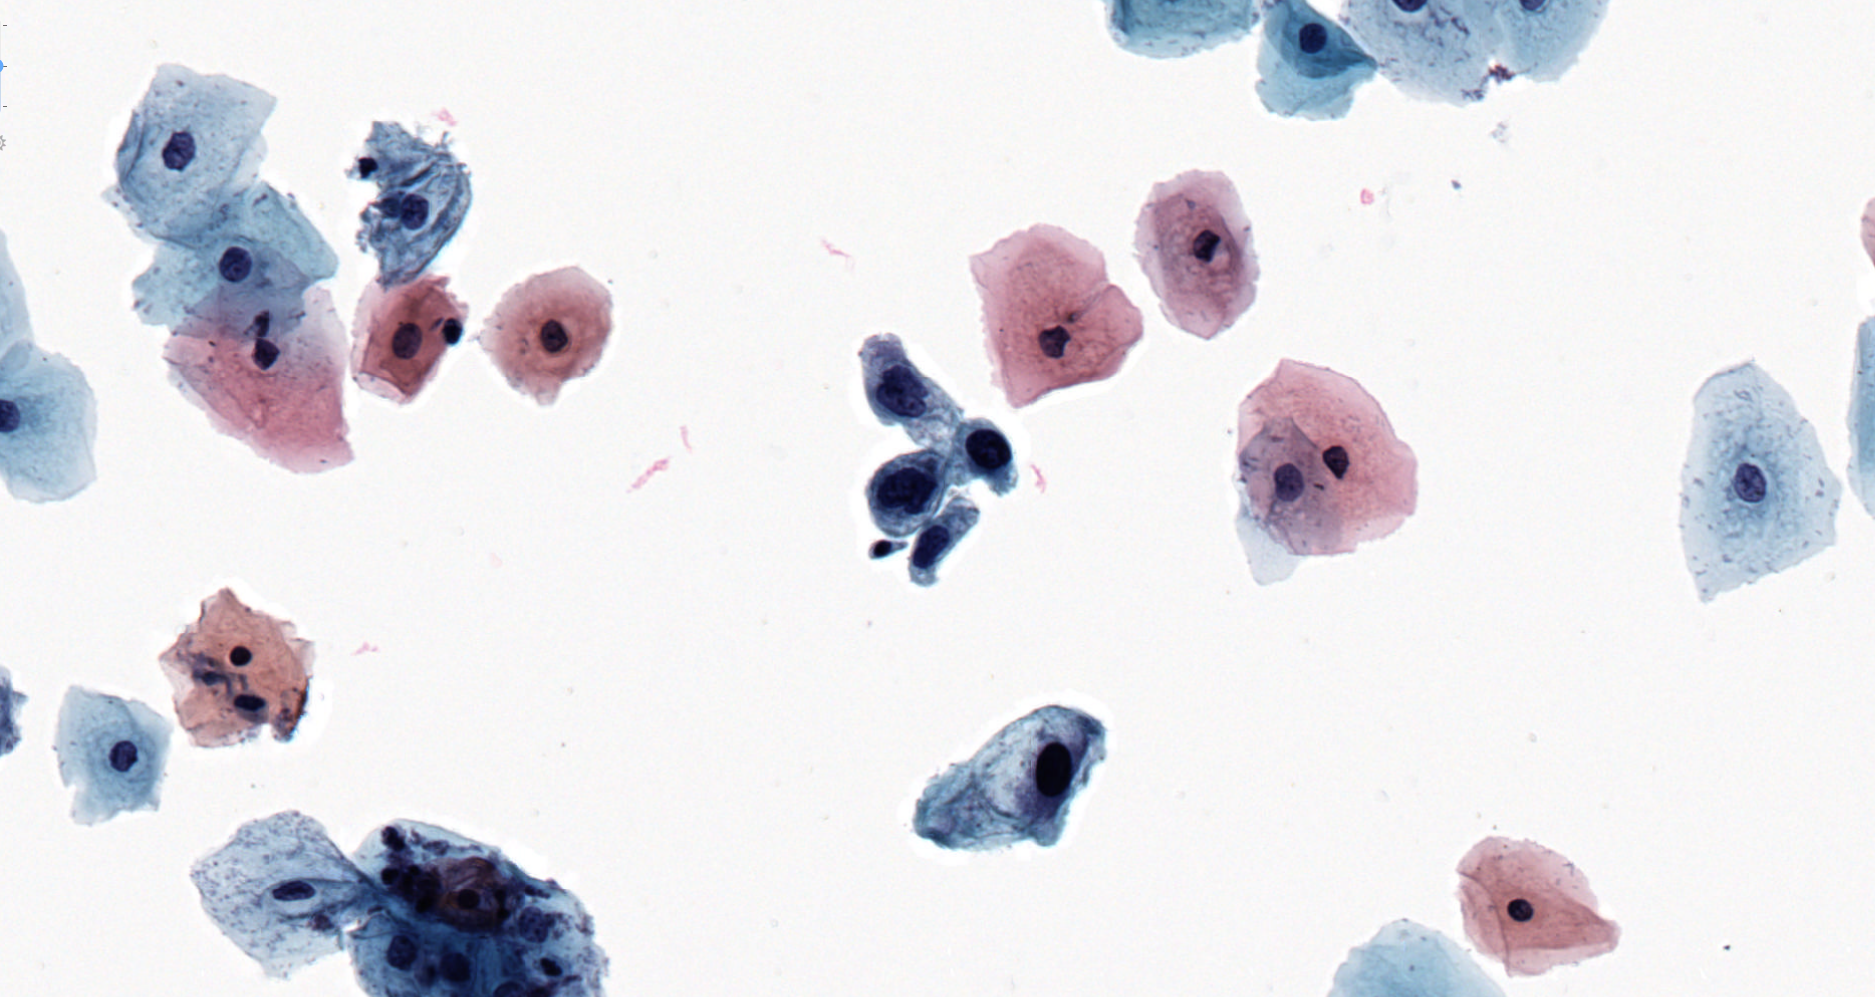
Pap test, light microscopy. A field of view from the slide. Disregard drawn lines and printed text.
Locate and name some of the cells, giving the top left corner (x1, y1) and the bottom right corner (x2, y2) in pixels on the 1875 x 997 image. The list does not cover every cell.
- x1=127, y1=553, x2=344, y2=756: superficial squamous cell(s)
- x1=443, y1=225, x2=653, y2=434: ASC-US
- x1=805, y1=290, x2=1038, y2=595: HSIL
- x1=890, y1=660, x2=1169, y2=895: LSIL
- x1=939, y1=192, x2=1166, y2=424: superficial squamous cell(s)
- x1=1111, y1=141, x2=1278, y2=349: superficial squamous cell(s)
- x1=1440, y1=794, x2=1642, y2=979: superficial squamous cell(s)